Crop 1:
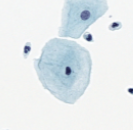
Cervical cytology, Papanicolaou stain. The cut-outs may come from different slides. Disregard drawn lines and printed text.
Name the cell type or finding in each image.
Read as intermediate squamous cell(s).
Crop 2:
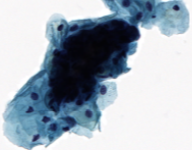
ASC-H. Category: epithelial cell abnormality, squamous.
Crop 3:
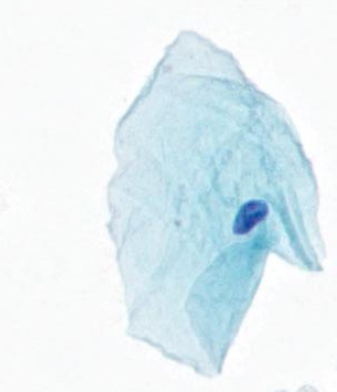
This shows intermediate squamous cell(s).
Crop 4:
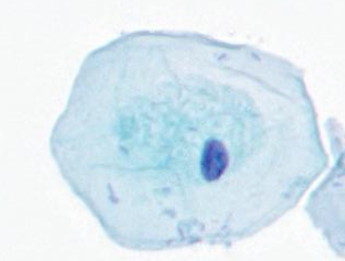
Intermediate squamous cell(s).
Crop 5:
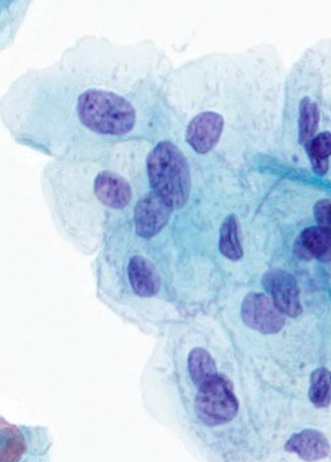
LSIL. Category: epithelial cell abnormality, squamous.
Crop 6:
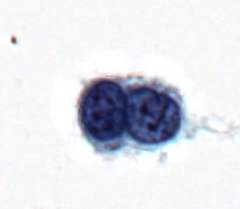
The finding here is atypical endocervical cells, favor neoplastic.
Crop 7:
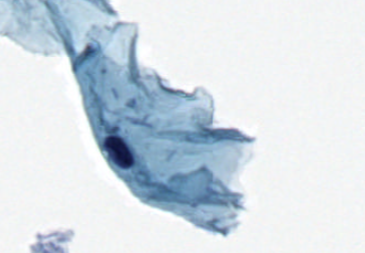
Interpretation: superficial squamous cell(s).
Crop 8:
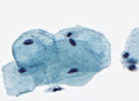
Read as intermediate squamous cell(s).